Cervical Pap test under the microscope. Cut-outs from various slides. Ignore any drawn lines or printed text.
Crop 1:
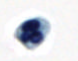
Finding: neutrophil(s)
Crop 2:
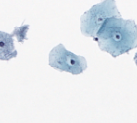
Finding: squamous cell(s) with a perinuclear halo